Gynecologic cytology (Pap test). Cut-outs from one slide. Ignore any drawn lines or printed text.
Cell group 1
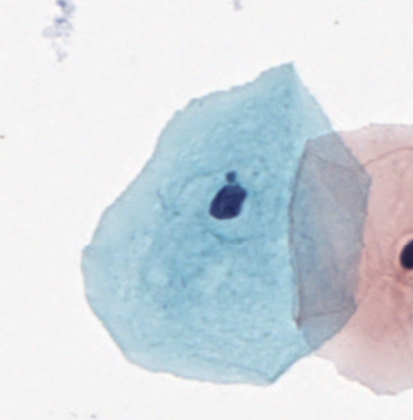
Seen here: intermediate squamous cell(s) (category: normal cellular component).
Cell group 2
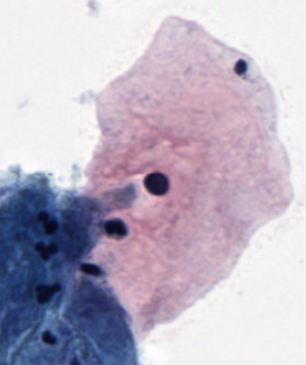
This shows superficial squamous cell(s).